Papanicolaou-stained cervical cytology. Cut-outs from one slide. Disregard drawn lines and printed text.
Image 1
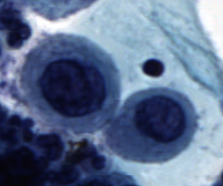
Seen here: ASC-H (category: epithelial cell abnormality, squamous).
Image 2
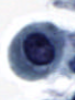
Parabasal cell(s). Category: normal cellular component.